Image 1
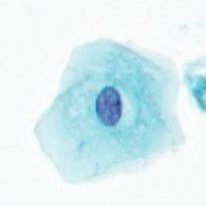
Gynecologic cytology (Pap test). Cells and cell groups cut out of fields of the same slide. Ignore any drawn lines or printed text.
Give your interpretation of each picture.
Intermediate squamous cell(s).
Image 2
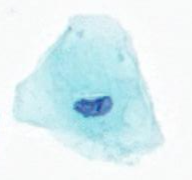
Read as intermediate squamous cell(s).
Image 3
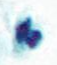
This shows polymorphonuclear neutrophil(s).
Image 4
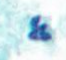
Interpretation: polymorphonuclear neutrophil(s).